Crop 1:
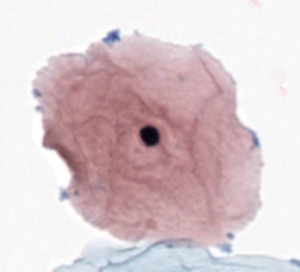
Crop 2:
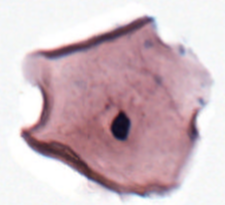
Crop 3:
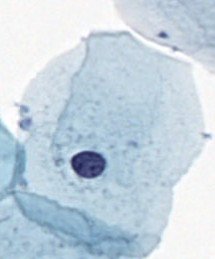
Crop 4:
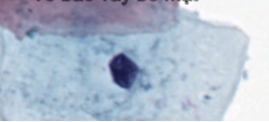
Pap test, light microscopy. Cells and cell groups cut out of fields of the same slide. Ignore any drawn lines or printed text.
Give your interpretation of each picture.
Crop 1: superficial squamous cell(s)
Crop 2: superficial squamous cell(s)
Crop 3: intermediate squamous cell(s)
Crop 4: intermediate squamous cell(s)